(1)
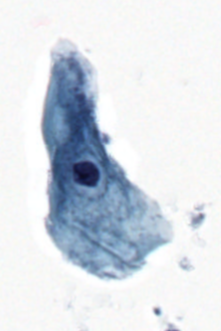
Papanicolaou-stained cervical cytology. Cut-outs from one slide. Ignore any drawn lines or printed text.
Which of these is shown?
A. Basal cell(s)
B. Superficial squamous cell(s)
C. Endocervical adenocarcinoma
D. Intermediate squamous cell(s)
B. Superficial squamous cell(s)
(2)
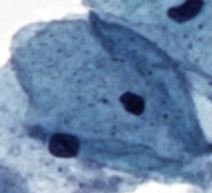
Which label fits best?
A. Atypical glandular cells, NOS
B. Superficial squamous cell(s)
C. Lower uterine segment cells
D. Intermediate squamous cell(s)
D. Intermediate squamous cell(s)